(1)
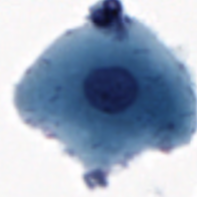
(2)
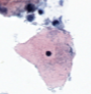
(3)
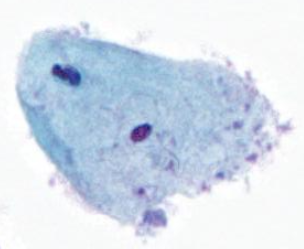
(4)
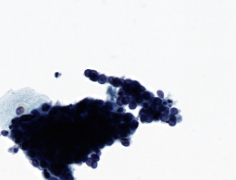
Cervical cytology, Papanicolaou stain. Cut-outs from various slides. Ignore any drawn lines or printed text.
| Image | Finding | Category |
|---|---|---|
| 1 | squamous metaplasia | non-neoplastic finding |
| 2 | superficial squamous cell(s) | normal cellular component |
| 3 | superficial squamous cell(s) | normal cellular component |
| 4 | ASC-H | epithelial cell abnormality, squamous |